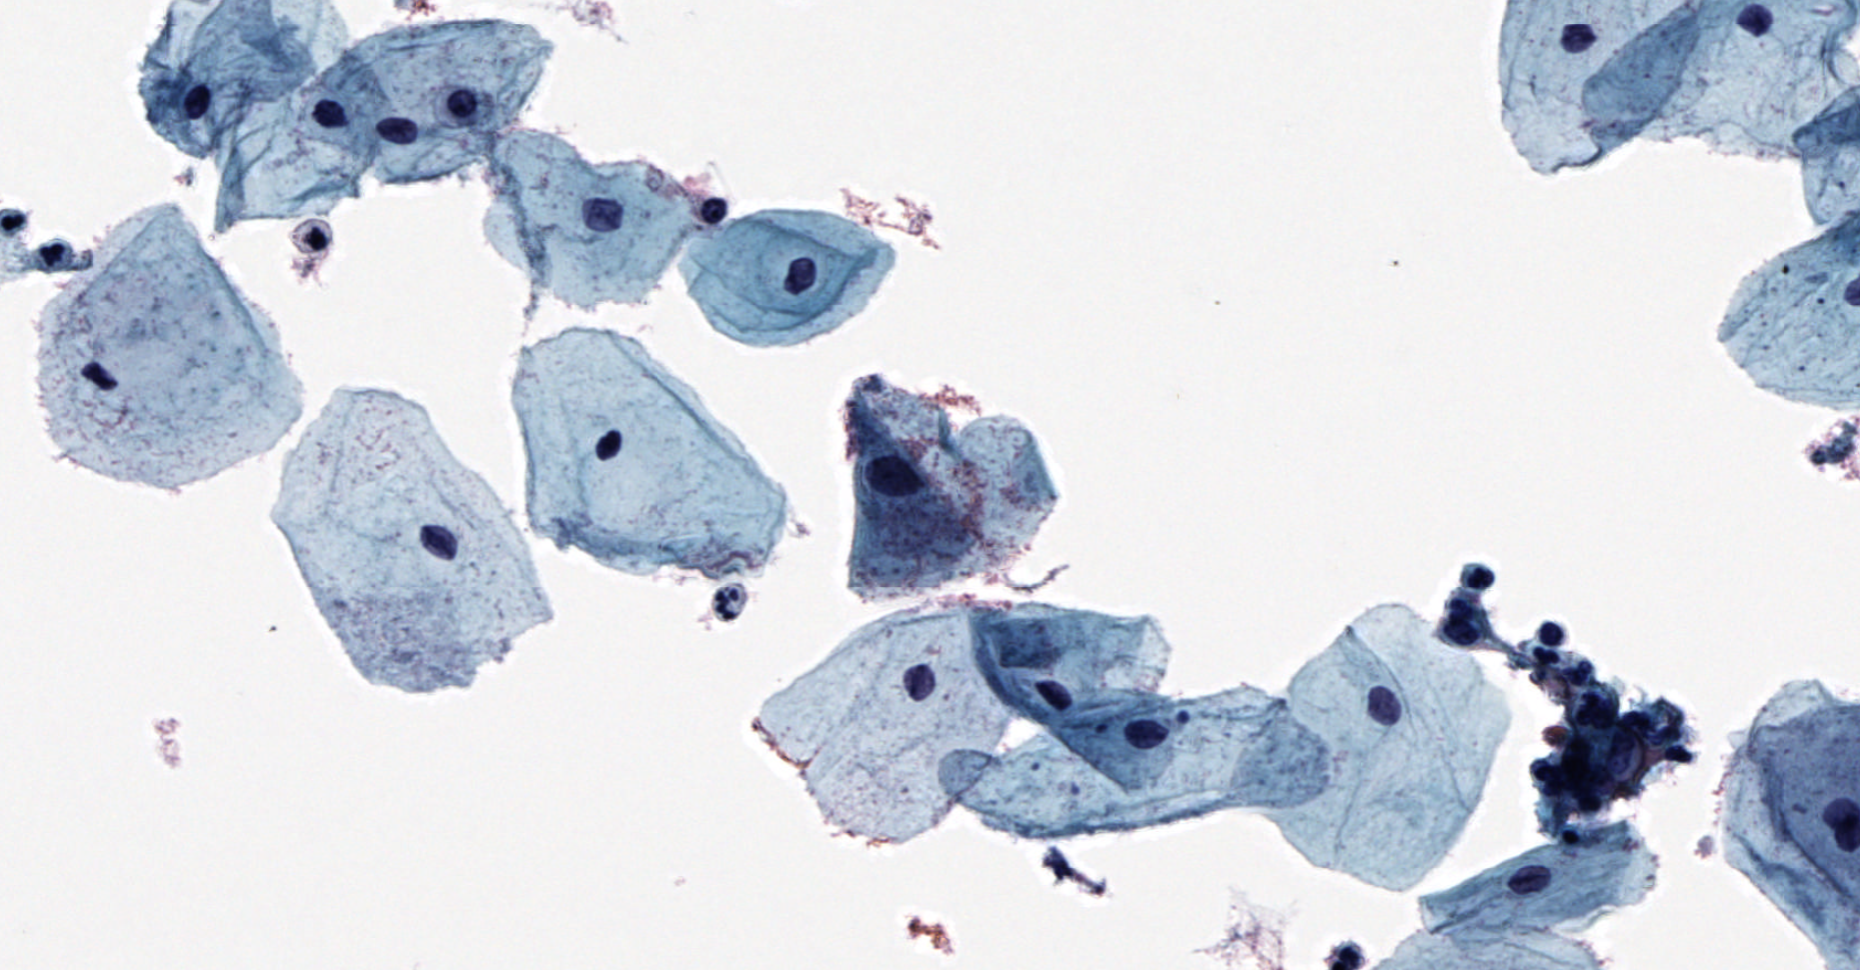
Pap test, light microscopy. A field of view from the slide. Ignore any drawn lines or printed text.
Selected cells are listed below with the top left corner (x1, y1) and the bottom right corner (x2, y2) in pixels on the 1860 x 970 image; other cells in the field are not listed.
1. Superficial squamous cell(s): x1=493, y1=319, x2=818, y2=618
2. Intermediate squamous cell(s): x1=1237, y1=541, x2=1482, y2=914